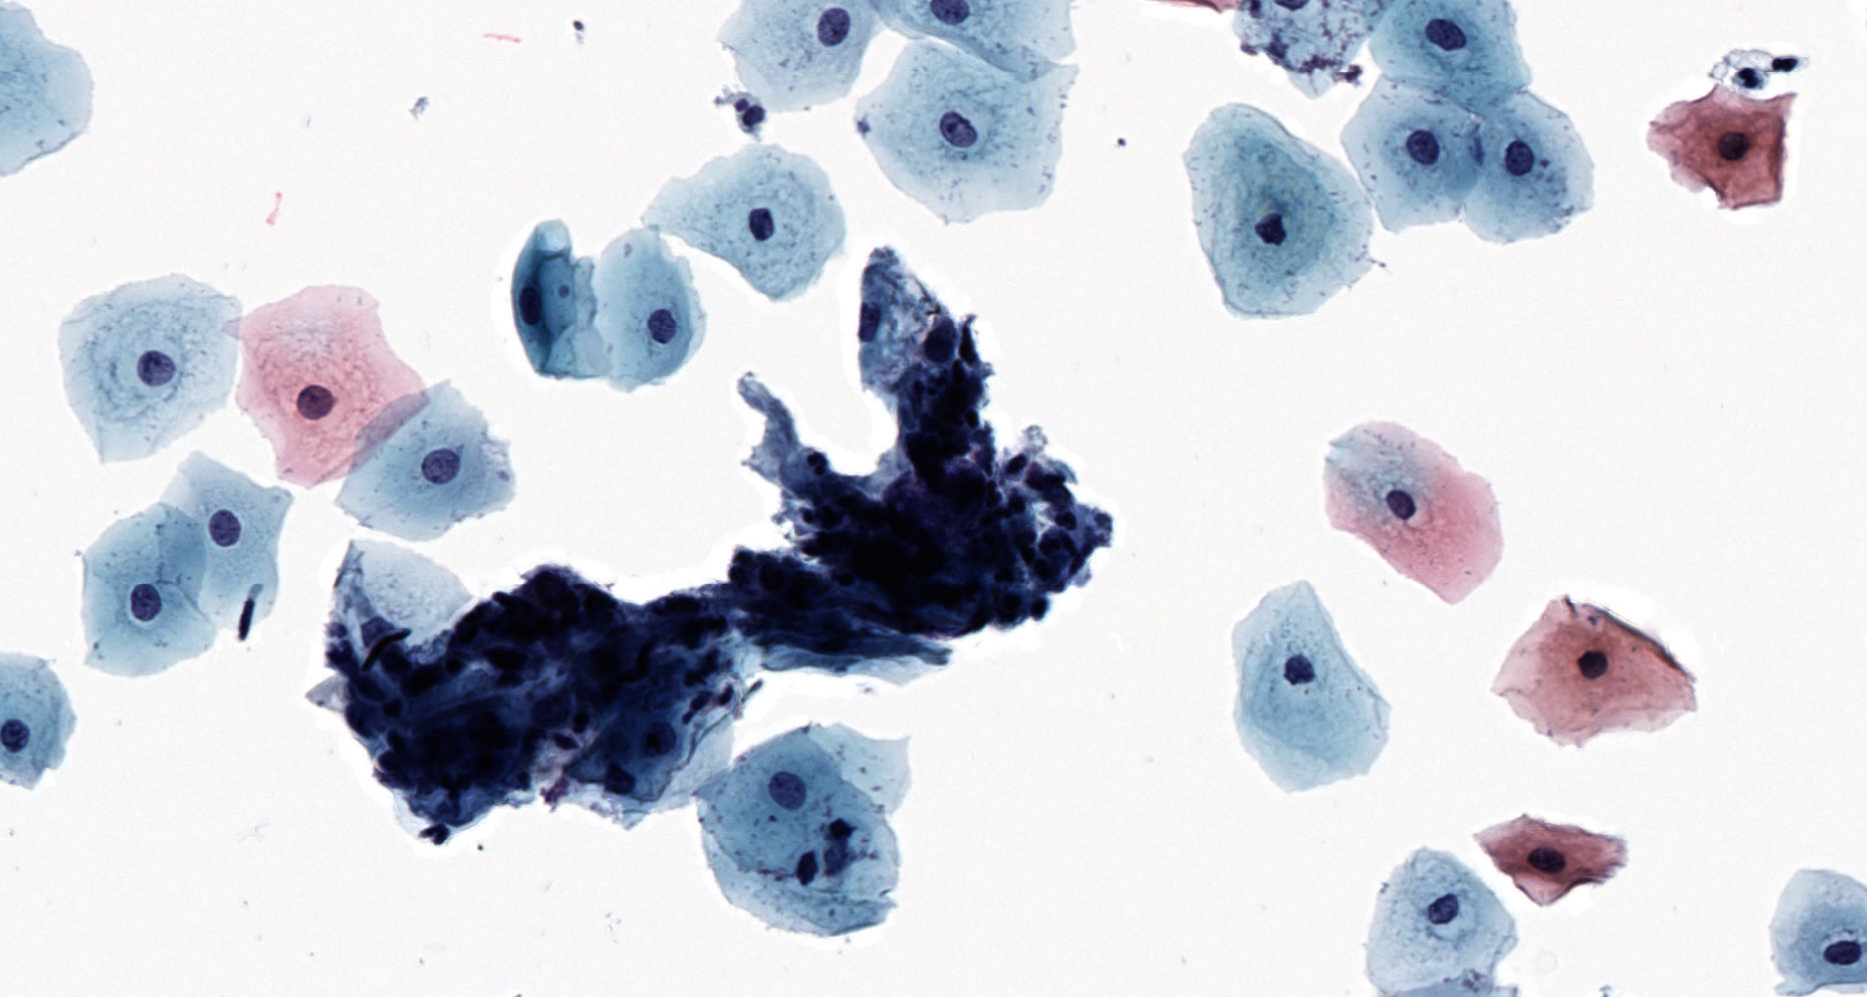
Cervical Pap test under the microscope.
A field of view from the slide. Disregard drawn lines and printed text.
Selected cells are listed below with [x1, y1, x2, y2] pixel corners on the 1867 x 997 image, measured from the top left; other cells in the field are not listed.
- [149, 318, 1221, 847]: endocervical cell(s)